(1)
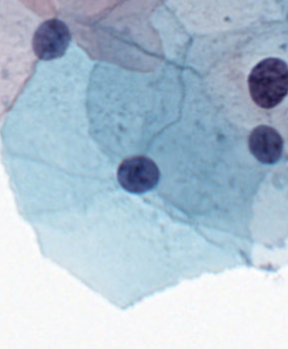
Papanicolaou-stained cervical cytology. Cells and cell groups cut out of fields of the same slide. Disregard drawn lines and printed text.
Interpretation: intermediate squamous cell(s).
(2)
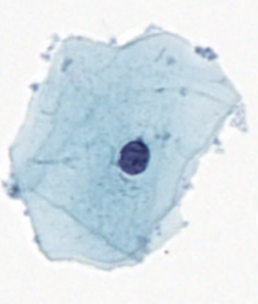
Intermediate squamous cell(s).
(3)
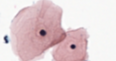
Superficial squamous cell(s).
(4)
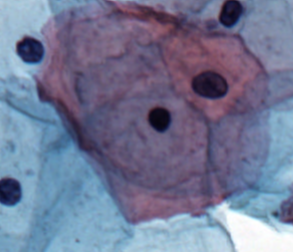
Seen here: superficial squamous cell(s) (category: normal cellular component).
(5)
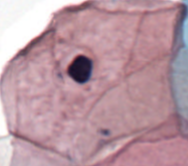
Seen here: superficial squamous cell(s) (category: normal cellular component).
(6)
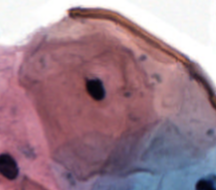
Superficial squamous cell(s).